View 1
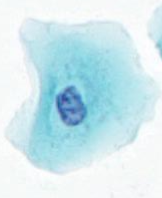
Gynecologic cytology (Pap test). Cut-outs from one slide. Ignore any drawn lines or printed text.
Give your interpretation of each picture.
Read as intermediate squamous cell(s).
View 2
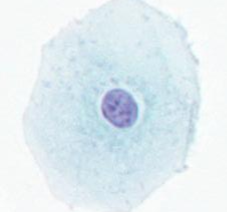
Intermediate squamous cell(s).
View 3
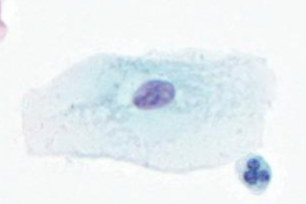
Read as intermediate squamous cell(s).
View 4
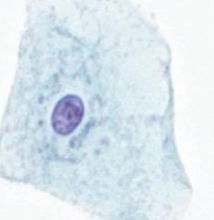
Interpretation: intermediate squamous cell(s).
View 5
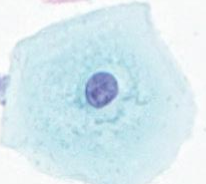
Seen here: intermediate squamous cell(s) (category: normal cellular component).
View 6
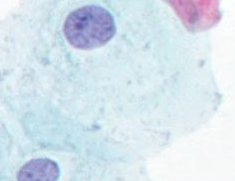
Seen here: intermediate squamous cell(s) (category: normal cellular component).